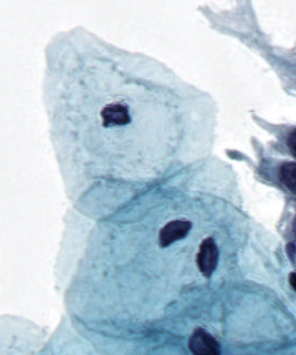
Pap test, light microscopy.
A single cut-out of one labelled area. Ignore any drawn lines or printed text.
Finding: superficial squamous cell(s)
Category: normal cellular component